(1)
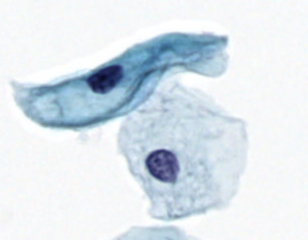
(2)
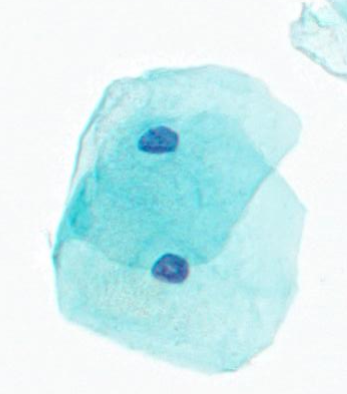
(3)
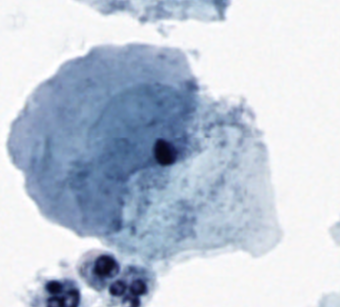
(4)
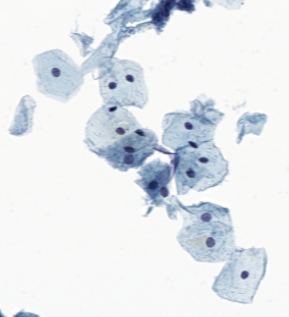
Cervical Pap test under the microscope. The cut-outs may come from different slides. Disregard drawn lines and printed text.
Image 1: intermediate squamous cell(s)
Image 2: intermediate squamous cell(s)
Image 3: superficial squamous cell(s)
Image 4: intermediate squamous cell(s)